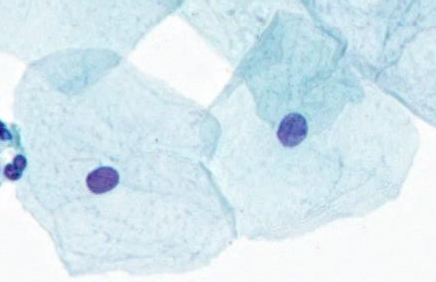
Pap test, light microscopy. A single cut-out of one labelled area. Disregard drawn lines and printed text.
Finding: intermediate squamous cell(s)
Category: normal cellular component